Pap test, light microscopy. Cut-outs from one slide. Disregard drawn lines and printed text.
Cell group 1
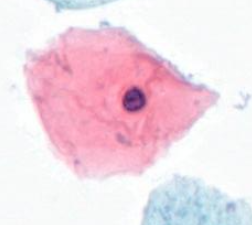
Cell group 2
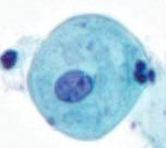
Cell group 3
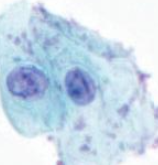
Cell group 1: superficial squamous cell(s)
Cell group 2: squamous metaplasia
Cell group 3: shift in flora suggestive of bacterial vaginosis